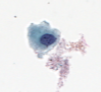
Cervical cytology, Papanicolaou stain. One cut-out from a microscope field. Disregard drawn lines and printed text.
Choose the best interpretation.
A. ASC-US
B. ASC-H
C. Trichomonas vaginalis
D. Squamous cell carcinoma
A. ASC-US